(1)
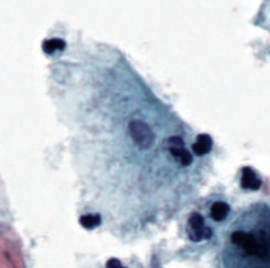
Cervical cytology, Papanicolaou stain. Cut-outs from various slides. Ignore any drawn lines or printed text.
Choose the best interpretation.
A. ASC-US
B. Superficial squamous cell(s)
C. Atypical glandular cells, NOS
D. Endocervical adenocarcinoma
B. Superficial squamous cell(s)
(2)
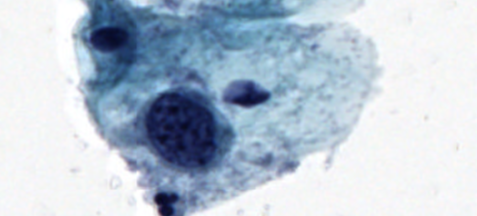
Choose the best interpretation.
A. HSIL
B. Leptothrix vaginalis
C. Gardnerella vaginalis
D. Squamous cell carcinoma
A. HSIL
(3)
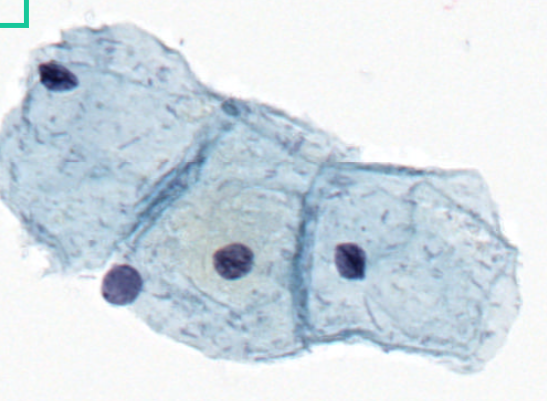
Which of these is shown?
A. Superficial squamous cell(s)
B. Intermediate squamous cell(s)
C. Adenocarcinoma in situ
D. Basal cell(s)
B. Intermediate squamous cell(s)